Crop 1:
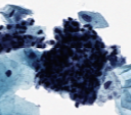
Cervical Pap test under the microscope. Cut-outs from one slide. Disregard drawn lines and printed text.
This shows neutrophil(s).
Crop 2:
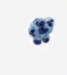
This shows neutrophil(s).
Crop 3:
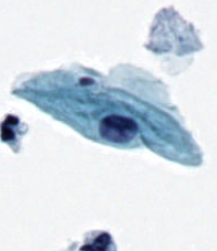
Intermediate squamous cell(s). Category: normal cellular component.